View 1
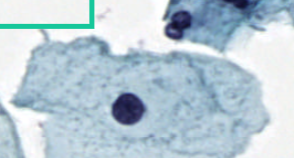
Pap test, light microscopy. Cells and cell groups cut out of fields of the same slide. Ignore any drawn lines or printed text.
Seen here: intermediate squamous cell(s) (category: normal cellular component).
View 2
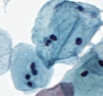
Seen here: intermediate squamous cell(s) (category: normal cellular component).
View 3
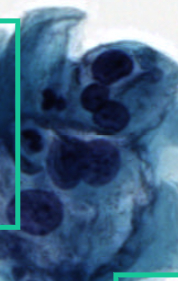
LSIL. Category: epithelial cell abnormality, squamous.
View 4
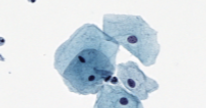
This shows intermediate squamous cell(s).
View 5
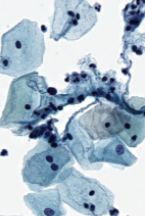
Intermediate squamous cell(s).